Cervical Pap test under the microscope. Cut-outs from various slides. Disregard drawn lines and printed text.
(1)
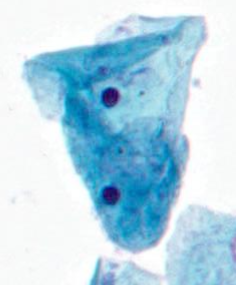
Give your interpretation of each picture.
This shows superficial squamous cell(s).
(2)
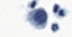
Interpretation: ASC-H.
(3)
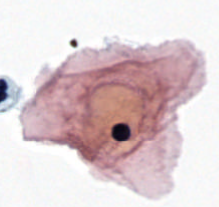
This shows superficial squamous cell(s).
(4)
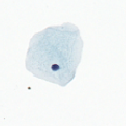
Read as superficial squamous cell(s).
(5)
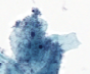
Gardnerella vaginalis.